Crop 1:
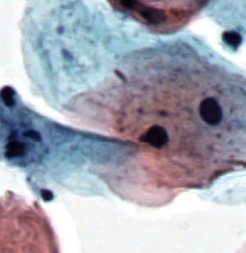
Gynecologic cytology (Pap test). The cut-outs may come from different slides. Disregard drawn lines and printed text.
Finding: superficial squamous cell(s)
Category: normal cellular component
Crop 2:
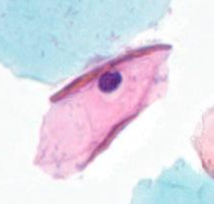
Finding: superficial squamous cell(s)
Category: normal cellular component
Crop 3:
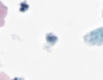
Finding: Trichomonas vaginalis
Category: organism
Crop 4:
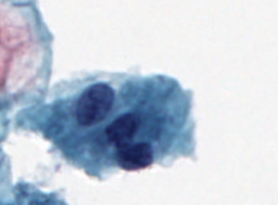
Finding: endocervical glandular cell(s)
Category: normal cellular component
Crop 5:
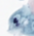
Finding: squamous cell(s) with a perinuclear halo